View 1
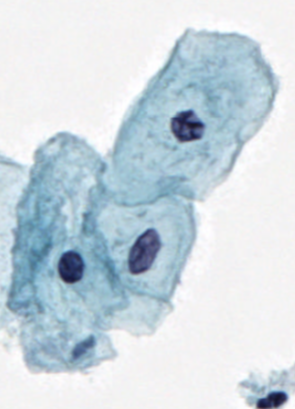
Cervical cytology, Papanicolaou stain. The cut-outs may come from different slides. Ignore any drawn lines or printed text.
Seen here: intermediate squamous cell(s) (category: normal cellular component).
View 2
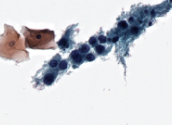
Read as atypical glandular cells, not otherwise specified (AGC-NOS).
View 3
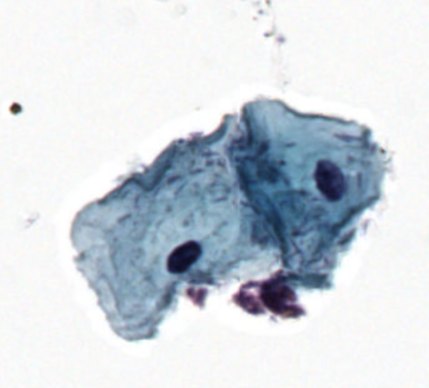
Read as superficial squamous cell(s).